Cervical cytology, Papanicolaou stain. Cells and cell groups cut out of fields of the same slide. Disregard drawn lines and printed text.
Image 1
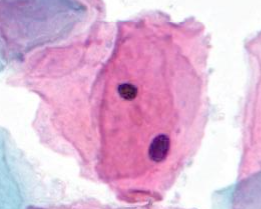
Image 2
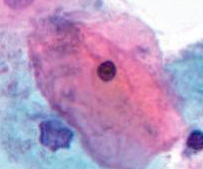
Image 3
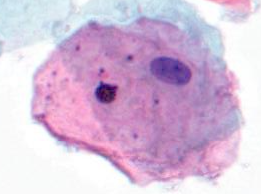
Image 1: superficial squamous cell(s)
Image 2: superficial squamous cell(s)
Image 3: superficial squamous cell(s)